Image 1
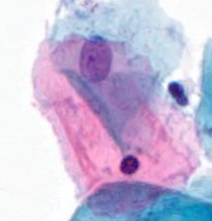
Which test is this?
Cervical Pap test under the microscope.
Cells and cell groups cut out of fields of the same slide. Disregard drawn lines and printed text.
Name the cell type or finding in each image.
Interpretation: low-grade squamous intraepithelial lesion (LSIL).
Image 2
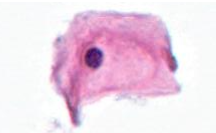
Superficial squamous cell(s). Category: normal cellular component.
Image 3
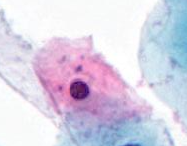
Read as superficial squamous cell(s).
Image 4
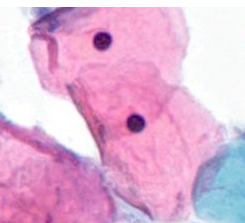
This shows superficial squamous cell(s).
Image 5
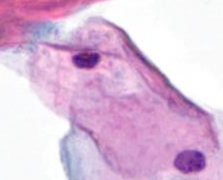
Interpretation: atypical squamous cells of undetermined significance (ASC-US).